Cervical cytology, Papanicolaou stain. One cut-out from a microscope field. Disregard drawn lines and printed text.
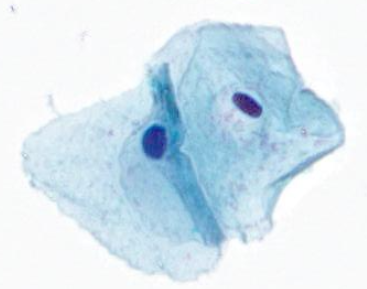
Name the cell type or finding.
Interpretation: superficial squamous cell(s).